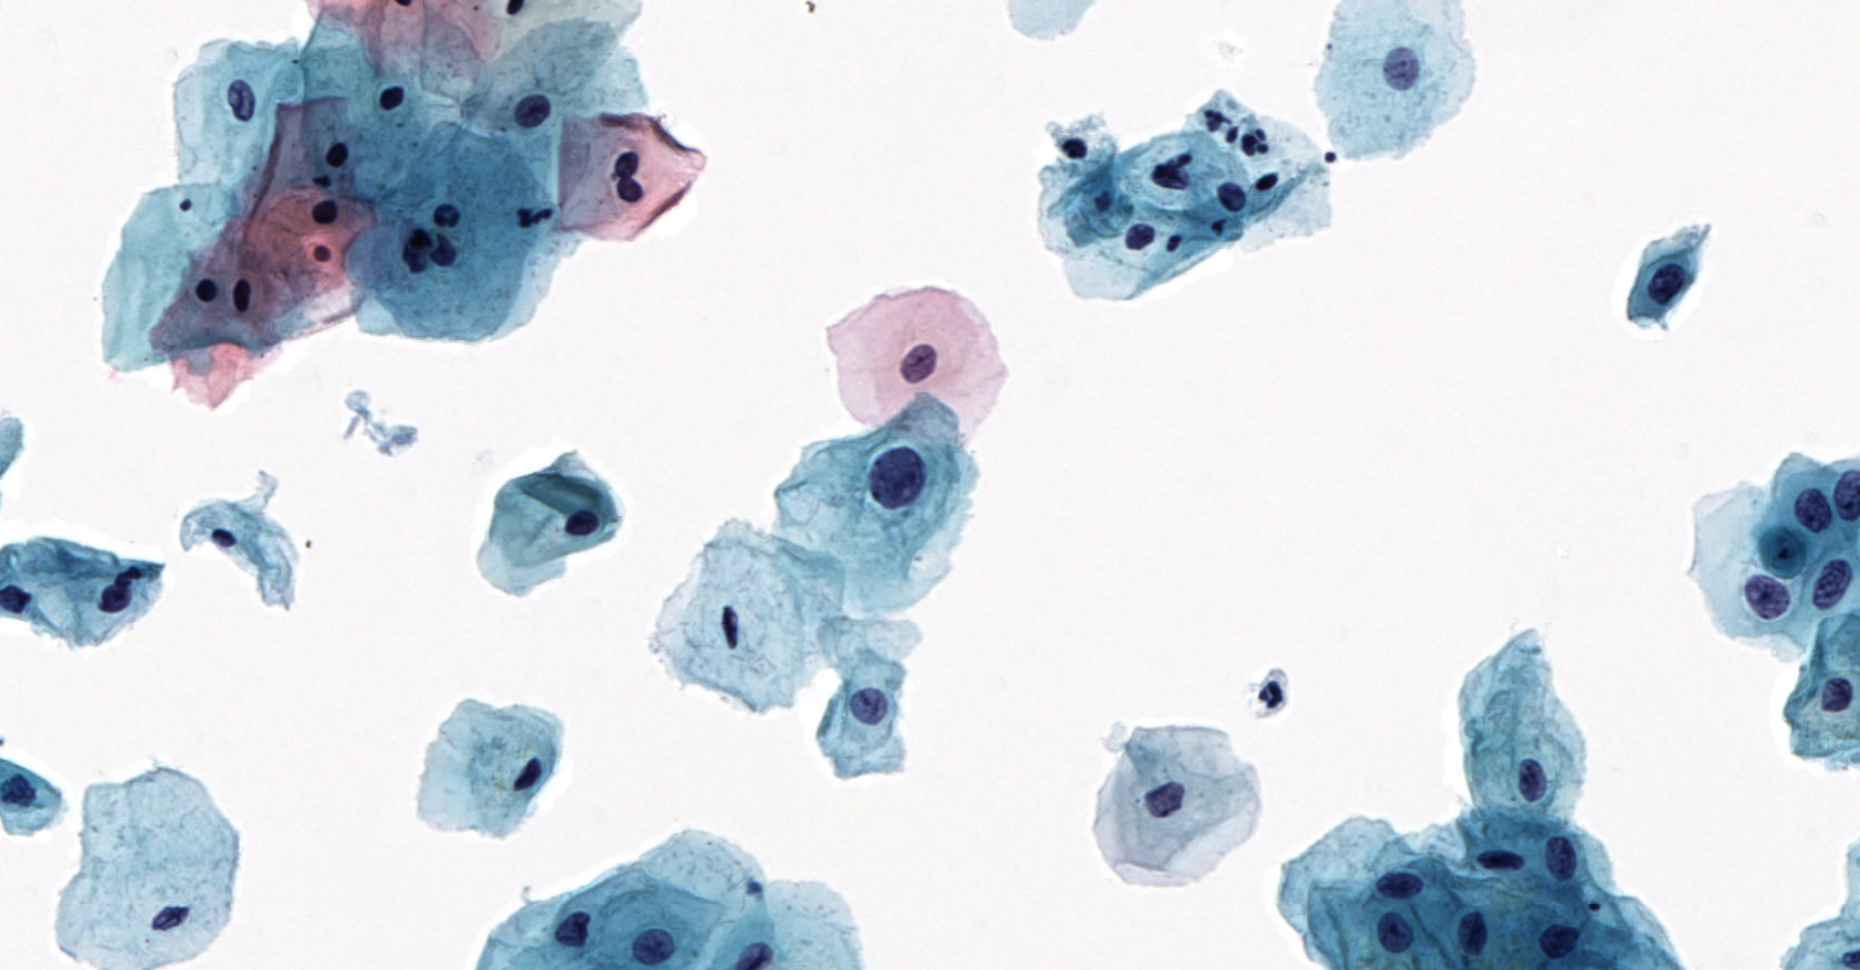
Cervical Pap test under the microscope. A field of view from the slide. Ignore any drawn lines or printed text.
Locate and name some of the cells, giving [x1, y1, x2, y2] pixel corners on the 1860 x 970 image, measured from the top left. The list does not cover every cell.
Intermediate squamous cell(s) at [22, 720, 341, 970]
ASC-US at [535, 92, 779, 292]
LSIL at [744, 383, 1057, 615]
Intermediate squamous cell(s) at [1049, 694, 1342, 908]
ASC-US at [1581, 222, 1746, 347]